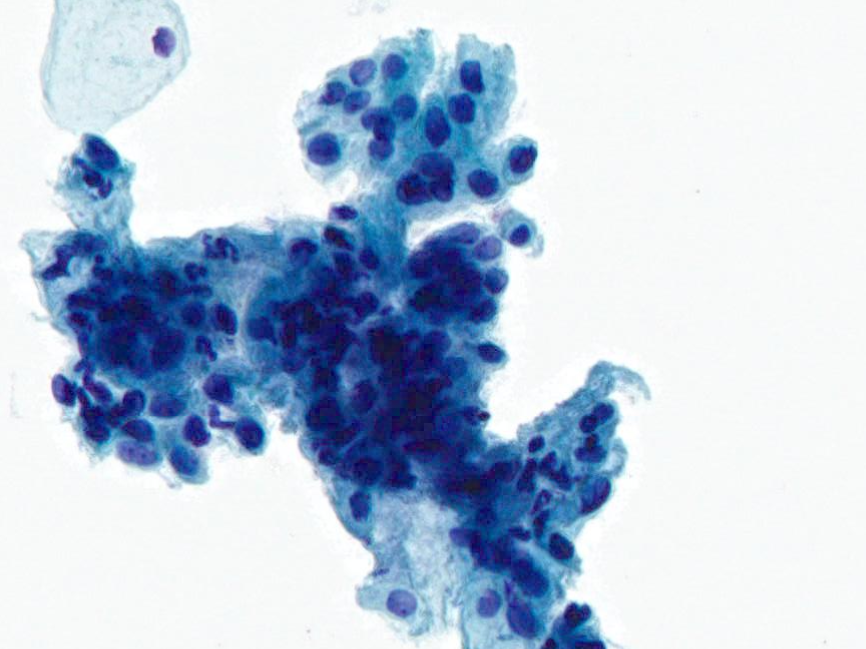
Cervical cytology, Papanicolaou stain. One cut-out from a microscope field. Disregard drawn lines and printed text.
This shows atypical endocervical cells, favor neoplastic.